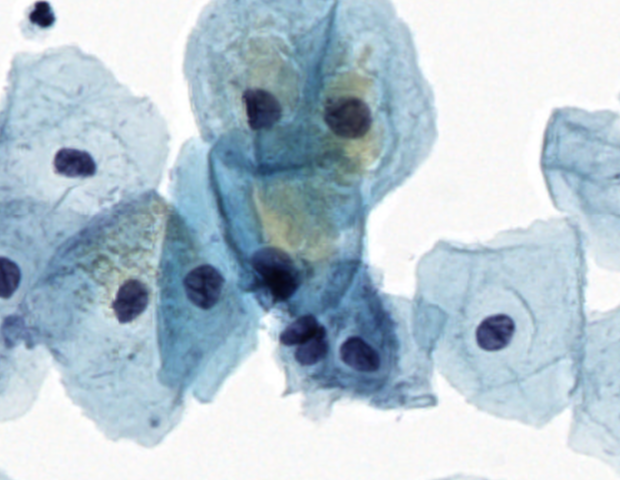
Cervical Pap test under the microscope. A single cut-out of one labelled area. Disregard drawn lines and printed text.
Intermediate squamous cell(s).